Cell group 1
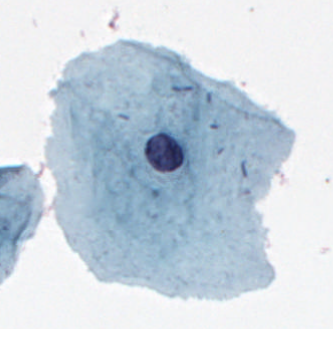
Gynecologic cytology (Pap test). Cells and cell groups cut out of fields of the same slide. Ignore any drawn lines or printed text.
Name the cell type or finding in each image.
Read as intermediate squamous cell(s).
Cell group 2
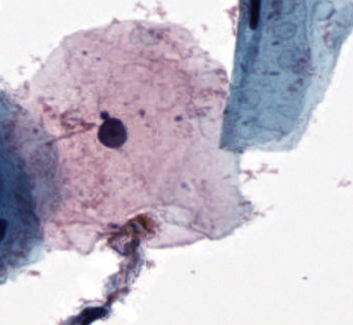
The finding here is superficial squamous cell(s).
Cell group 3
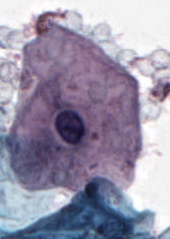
This shows superficial squamous cell(s).
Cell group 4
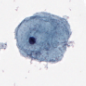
The finding here is intermediate squamous cell(s).
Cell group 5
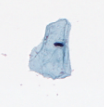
The finding here is intermediate squamous cell(s).
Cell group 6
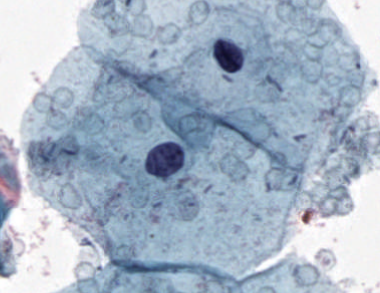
Interpretation: intermediate squamous cell(s).
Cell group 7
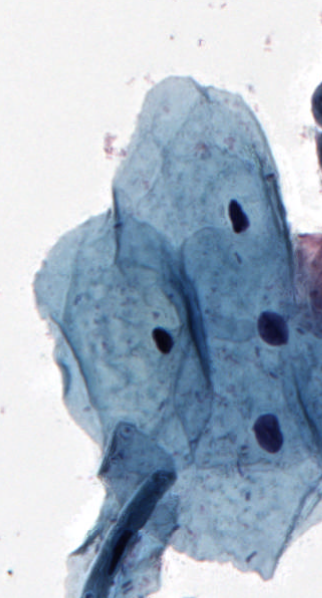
This shows intermediate squamous cell(s).
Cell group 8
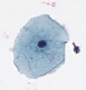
This shows intermediate squamous cell(s).